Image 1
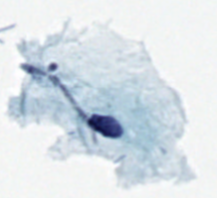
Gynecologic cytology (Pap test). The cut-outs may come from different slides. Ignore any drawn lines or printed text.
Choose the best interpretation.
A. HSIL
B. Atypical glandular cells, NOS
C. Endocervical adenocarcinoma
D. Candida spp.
D. Candida spp.
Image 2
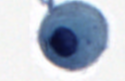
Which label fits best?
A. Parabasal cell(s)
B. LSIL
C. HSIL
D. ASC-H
A. Parabasal cell(s)
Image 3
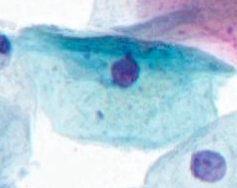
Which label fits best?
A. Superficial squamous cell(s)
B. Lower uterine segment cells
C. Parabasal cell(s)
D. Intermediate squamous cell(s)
D. Intermediate squamous cell(s)